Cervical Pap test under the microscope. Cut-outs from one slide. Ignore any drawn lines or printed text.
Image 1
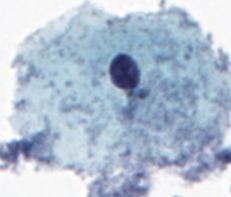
Interpretation: intermediate squamous cell(s).
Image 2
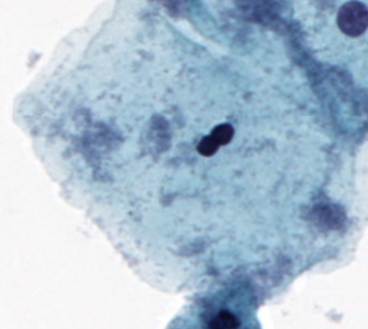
Seen here: superficial squamous cell(s) (category: normal cellular component).
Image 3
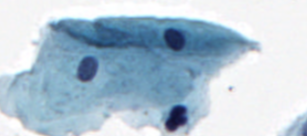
Interpretation: superficial squamous cell(s).
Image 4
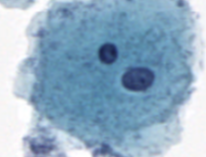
Interpretation: intermediate squamous cell(s).